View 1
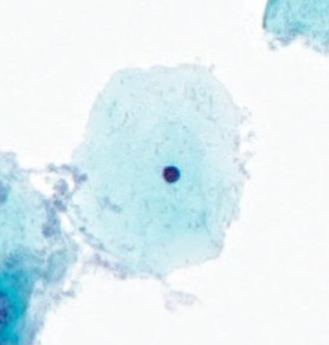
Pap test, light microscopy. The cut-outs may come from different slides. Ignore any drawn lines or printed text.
Interpretation: superficial squamous cell(s).
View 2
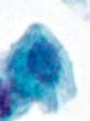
Seen here: squamous metaplasia (category: non-neoplastic finding).
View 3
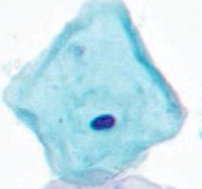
This shows superficial squamous cell(s).
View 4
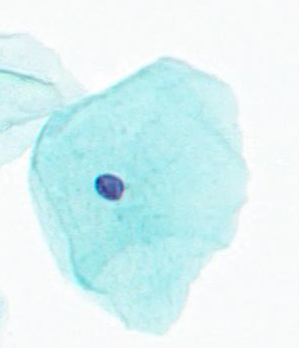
Read as superficial squamous cell(s).
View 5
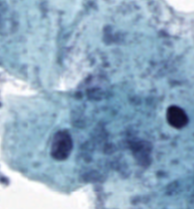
Read as Gardnerella vaginalis (shift in flora suggestive of bacterial vaginosis).
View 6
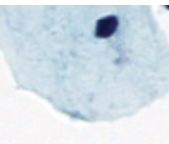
Superficial squamous cell(s). Category: normal cellular component.